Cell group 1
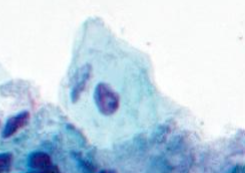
Gynecologic cytology (Pap test).
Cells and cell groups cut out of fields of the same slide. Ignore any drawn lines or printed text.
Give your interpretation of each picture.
The finding here is intermediate squamous cell(s).
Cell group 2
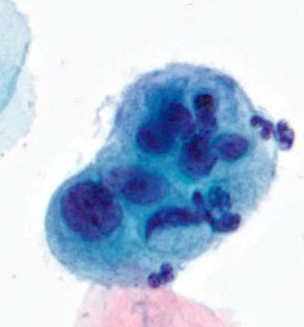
Interpretation: squamous cell(s) with repair.
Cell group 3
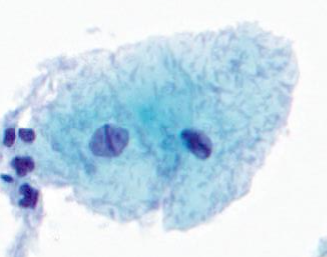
Intermediate squamous cell(s). Category: normal cellular component.
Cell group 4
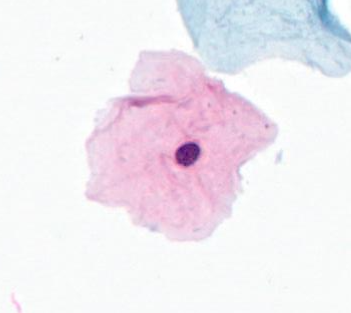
Read as superficial squamous cell(s).
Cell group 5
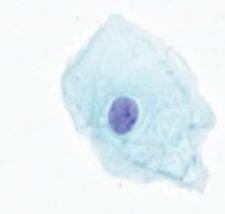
Intermediate squamous cell(s).